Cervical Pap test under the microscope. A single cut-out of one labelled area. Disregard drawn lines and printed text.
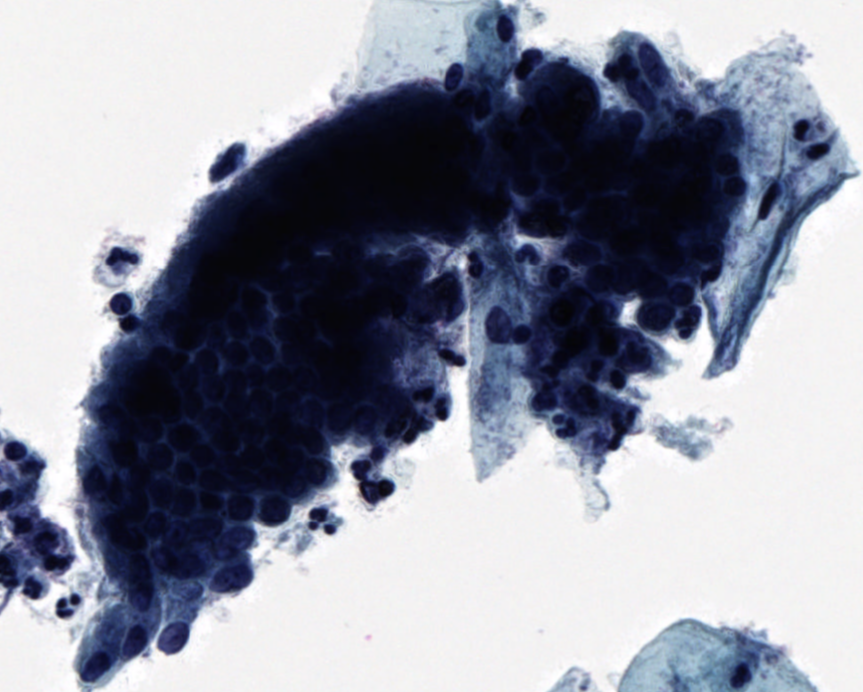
{"finding": "endocervical cell(s)", "category": "normal cellular component"}